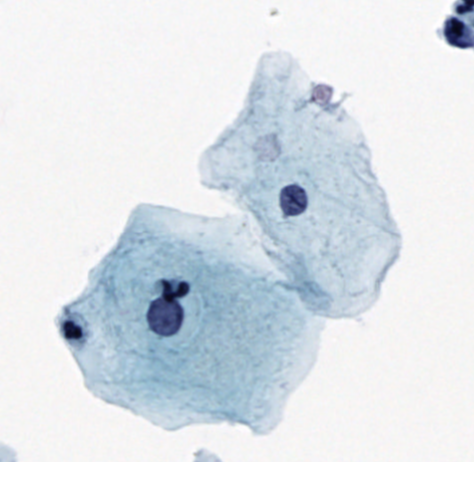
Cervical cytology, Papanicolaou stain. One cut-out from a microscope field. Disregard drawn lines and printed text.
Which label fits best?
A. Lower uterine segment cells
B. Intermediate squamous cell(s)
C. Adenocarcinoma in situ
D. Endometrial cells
B. Intermediate squamous cell(s)